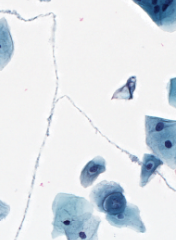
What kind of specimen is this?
Cervical Pap test under the microscope.
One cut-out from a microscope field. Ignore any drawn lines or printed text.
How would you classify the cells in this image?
Seen here: Candida spp. (category: organism).